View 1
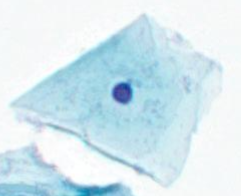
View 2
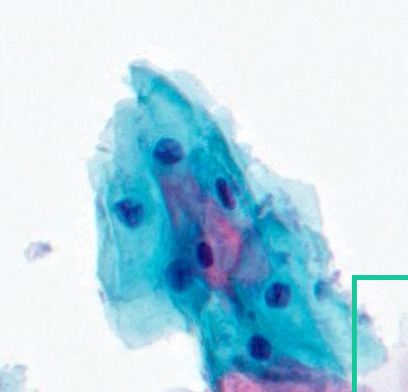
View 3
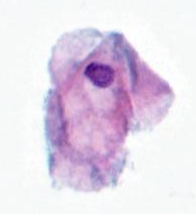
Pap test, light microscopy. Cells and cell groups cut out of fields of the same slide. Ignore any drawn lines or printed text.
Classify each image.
View 1: superficial squamous cell(s)
View 2: intermediate squamous cell(s)
View 3: superficial squamous cell(s)